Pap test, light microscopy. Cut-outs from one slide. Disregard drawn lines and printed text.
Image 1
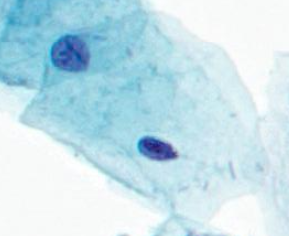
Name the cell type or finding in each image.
Superficial squamous cell(s).
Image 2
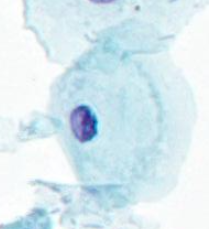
Interpretation: superficial squamous cell(s).
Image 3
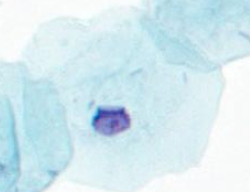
Superficial squamous cell(s). Category: normal cellular component.
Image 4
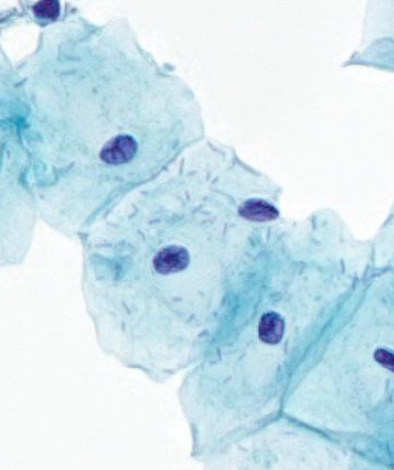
This shows superficial squamous cell(s).
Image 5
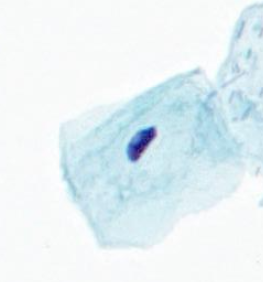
This shows superficial squamous cell(s).
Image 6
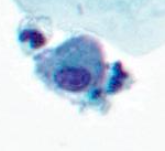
Read as squamous metaplasia.